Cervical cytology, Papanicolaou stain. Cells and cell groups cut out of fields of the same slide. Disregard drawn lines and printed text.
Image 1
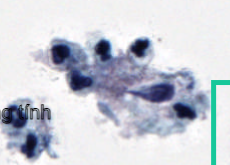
Interpretation: polymorphonuclear neutrophil(s).
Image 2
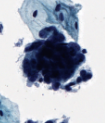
The finding here is atypical glandular cells, favor neoplastic (AGC-FN).
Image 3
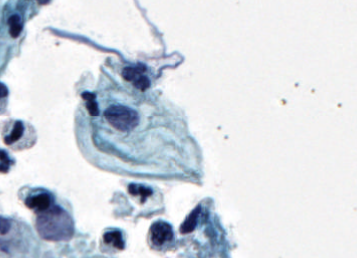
Intermediate squamous cell(s).
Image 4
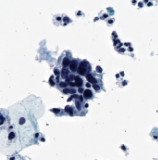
Seen here: adenocarcinoma, not otherwise specified (category: epithelial cell abnormality, glandular).
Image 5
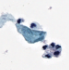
Intermediate squamous cell(s). Category: normal cellular component.